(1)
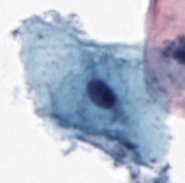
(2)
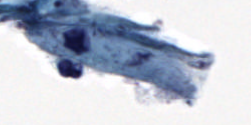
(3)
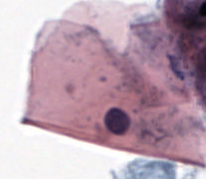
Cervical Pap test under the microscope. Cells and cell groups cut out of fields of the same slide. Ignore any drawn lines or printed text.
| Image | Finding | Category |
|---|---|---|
| 1 | intermediate squamous cell(s) | normal cellular component |
| 2 | intermediate squamous cell(s) | normal cellular component |
| 3 | superficial squamous cell(s) | normal cellular component |